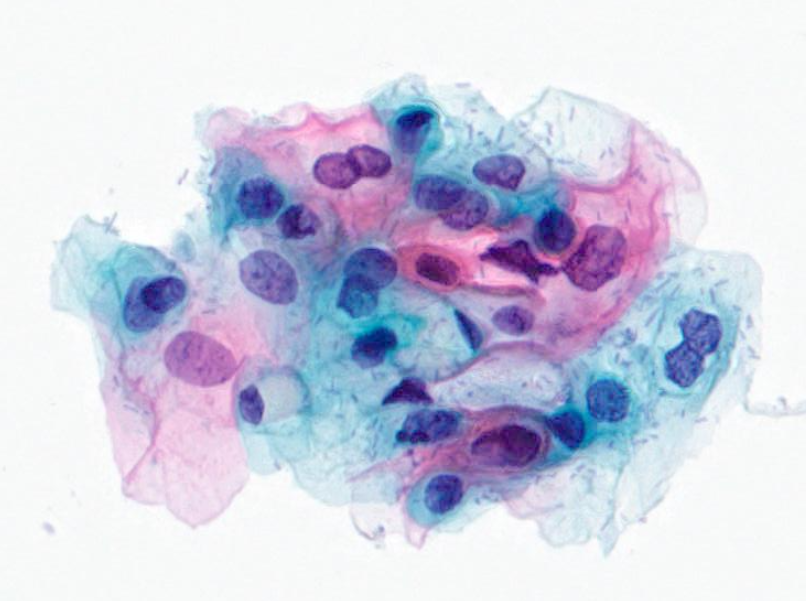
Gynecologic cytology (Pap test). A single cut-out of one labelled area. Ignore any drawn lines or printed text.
Low-grade squamous intraepithelial lesion (LSIL).